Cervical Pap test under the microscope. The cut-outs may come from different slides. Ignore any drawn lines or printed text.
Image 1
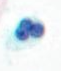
Read as neutrophil(s).
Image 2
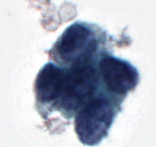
This shows adenocarcinoma, NOS.
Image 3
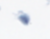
This shows Trichomonas vaginalis.
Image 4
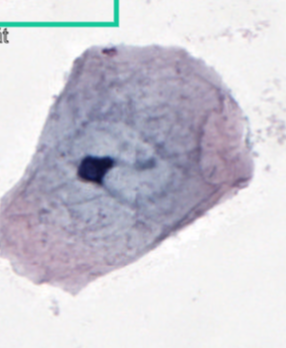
Superficial squamous cell(s). Category: normal cellular component.
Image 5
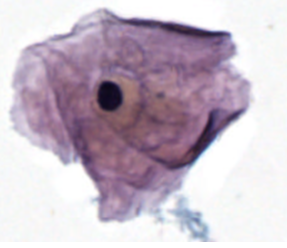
This shows superficial squamous cell(s).
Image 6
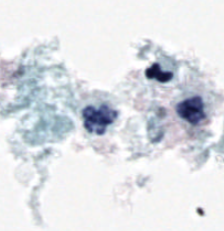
The finding here is neutrophil(s).
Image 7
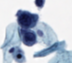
The finding here is ASC-H.
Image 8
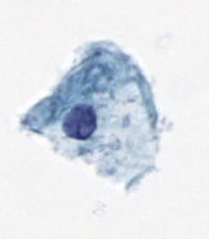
The finding here is squamous metaplasia.